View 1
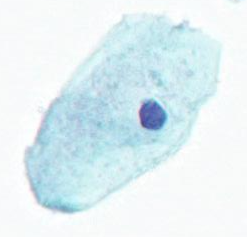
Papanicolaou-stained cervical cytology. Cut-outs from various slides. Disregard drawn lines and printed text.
Intermediate squamous cell(s). Category: normal cellular component.
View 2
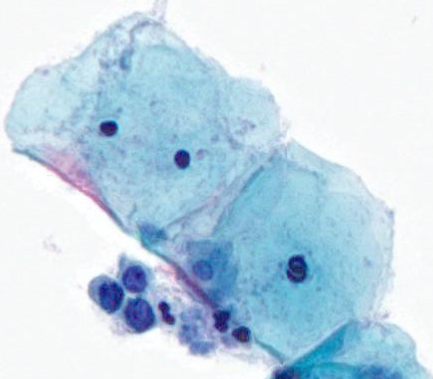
Interpretation: superficial squamous cell(s).
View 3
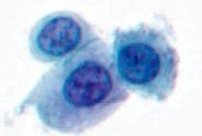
Interpretation: atypical squamous cells, cannot exclude HSIL (ASC-H).
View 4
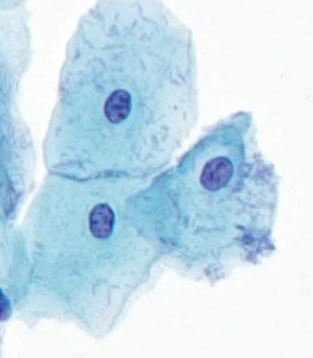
This shows intermediate squamous cell(s).
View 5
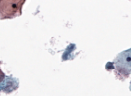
Trichomonas vaginalis. Category: organism.
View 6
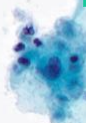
Interpretation: Trichomonas vaginalis.